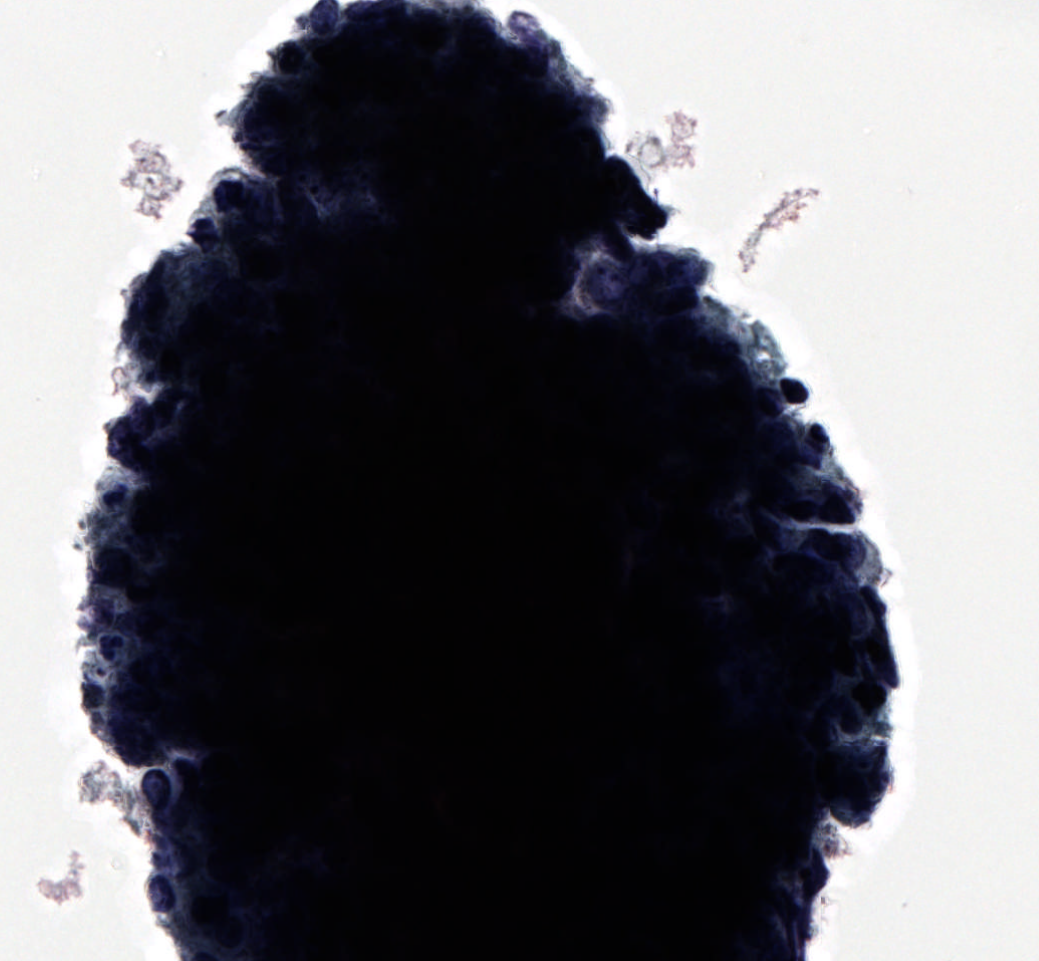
Gynecologic cytology (Pap test).
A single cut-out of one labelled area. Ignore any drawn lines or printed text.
This shows high-grade squamous intraepithelial lesion (HSIL).